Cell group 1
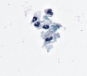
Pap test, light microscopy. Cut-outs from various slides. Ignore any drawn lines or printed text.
Interpretation: neutrophil(s).
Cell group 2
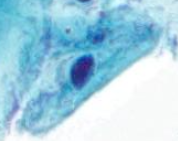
Read as superficial squamous cell(s).
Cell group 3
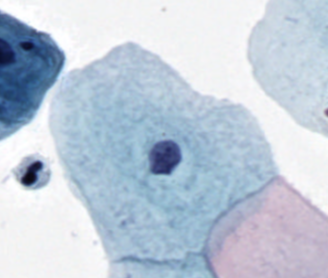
Intermediate squamous cell(s).